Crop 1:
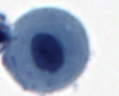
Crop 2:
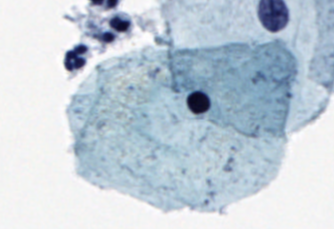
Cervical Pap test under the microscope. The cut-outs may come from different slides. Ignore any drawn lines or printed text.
Crop 1: parabasal cell(s)
Crop 2: superficial squamous cell(s)